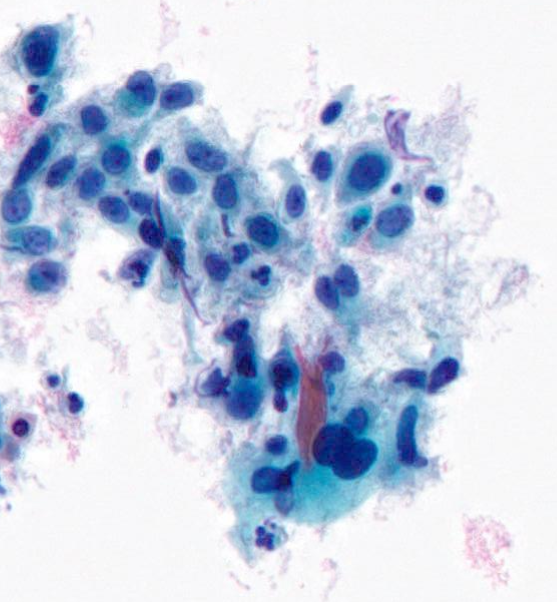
Cervical cytology, Papanicolaou stain.
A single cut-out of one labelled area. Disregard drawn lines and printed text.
Interpretation: HSIL.